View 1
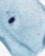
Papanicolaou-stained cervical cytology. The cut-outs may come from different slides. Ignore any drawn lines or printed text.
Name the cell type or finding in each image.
Read as superficial squamous cell(s).
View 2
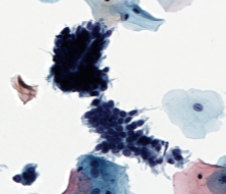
Read as endocervical cell(s).
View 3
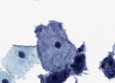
Interpretation: Gardnerella vaginalis.
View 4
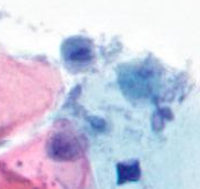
Trichomonas vaginalis. Category: organism.
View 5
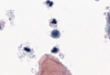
The finding here is Trichomonas vaginalis.
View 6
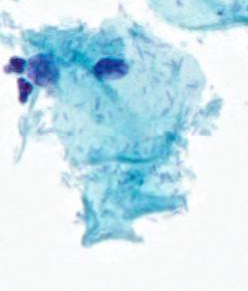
Seen here: intermediate squamous cell(s) (category: normal cellular component).
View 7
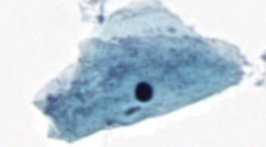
Superficial squamous cell(s). Category: normal cellular component.
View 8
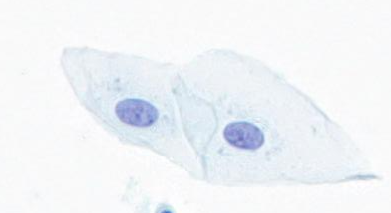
The finding here is intermediate squamous cell(s).